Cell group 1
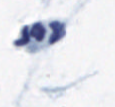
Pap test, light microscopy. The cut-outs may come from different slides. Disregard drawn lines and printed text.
Read as neutrophil(s).
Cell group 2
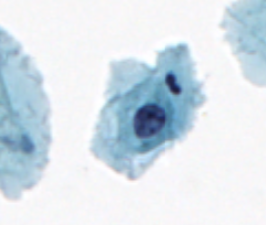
Interpretation: intermediate squamous cell(s).
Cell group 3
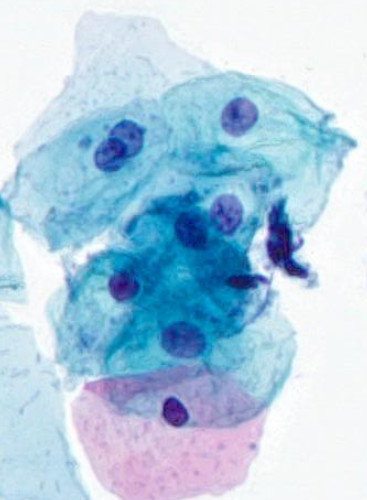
Interpretation: intermediate squamous cell(s).